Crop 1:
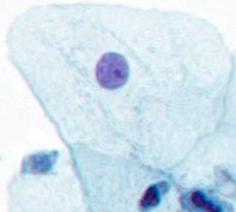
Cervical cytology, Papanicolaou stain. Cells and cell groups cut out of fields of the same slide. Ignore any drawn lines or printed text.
Finding: intermediate squamous cell(s)
Category: normal cellular component
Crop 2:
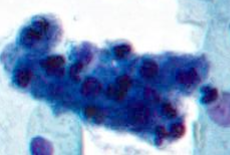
Finding: polymorphonuclear neutrophil(s)
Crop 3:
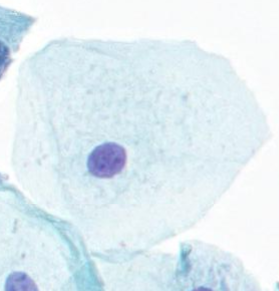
Finding: intermediate squamous cell(s)
Category: normal cellular component
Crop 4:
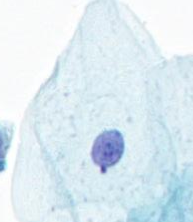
Finding: intermediate squamous cell(s)
Category: normal cellular component
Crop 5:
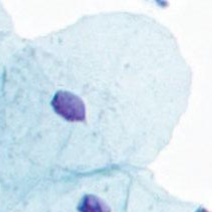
Finding: intermediate squamous cell(s)
Category: normal cellular component